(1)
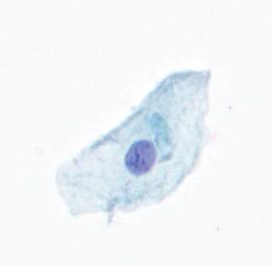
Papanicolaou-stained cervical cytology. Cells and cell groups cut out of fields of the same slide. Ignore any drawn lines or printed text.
Finding: intermediate squamous cell(s)
Category: normal cellular component
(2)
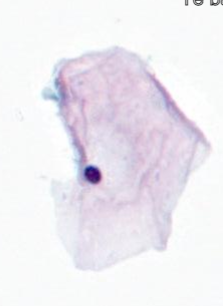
Finding: superficial squamous cell(s)
Category: normal cellular component